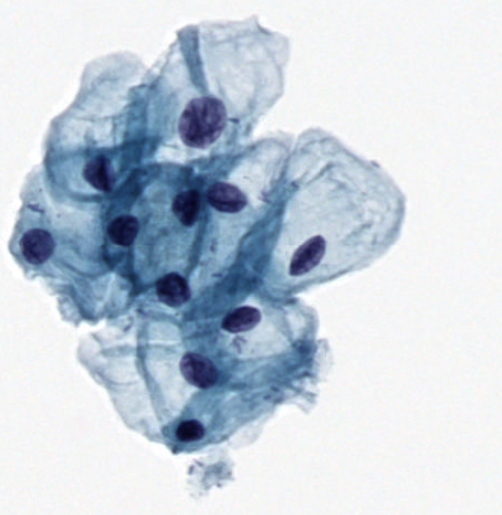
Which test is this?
Pap test, light microscopy.
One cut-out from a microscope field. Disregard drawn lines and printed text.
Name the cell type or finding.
Intermediate squamous cell(s). Category: normal cellular component.